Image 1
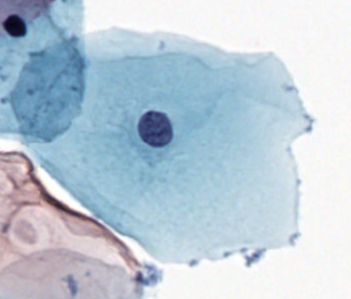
Papanicolaou-stained cervical cytology.
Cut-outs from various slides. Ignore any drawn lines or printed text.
Intermediate squamous cell(s). Category: normal cellular component.
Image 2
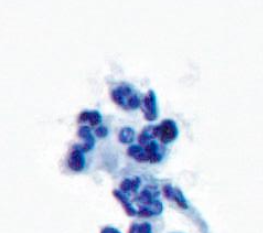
The finding here is neutrophil(s).
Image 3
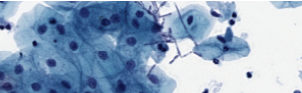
Read as Candida spp.